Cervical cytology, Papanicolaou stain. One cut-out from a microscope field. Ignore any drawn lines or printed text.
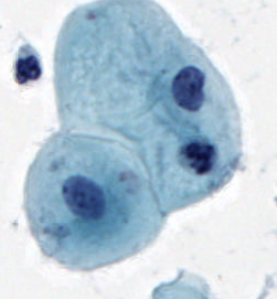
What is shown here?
Intermediate squamous cell(s). Category: normal cellular component.